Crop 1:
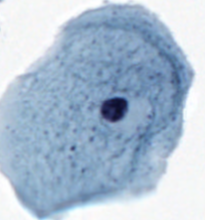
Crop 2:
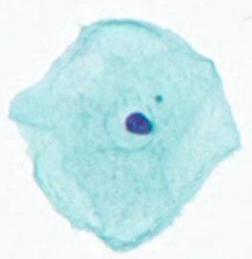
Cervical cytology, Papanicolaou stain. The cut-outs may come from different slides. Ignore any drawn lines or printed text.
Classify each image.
Crop 1: intermediate squamous cell(s)
Crop 2: intermediate squamous cell(s)